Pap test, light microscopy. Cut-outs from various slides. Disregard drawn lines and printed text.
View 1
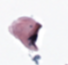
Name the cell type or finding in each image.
Interpretation: keratotic change.
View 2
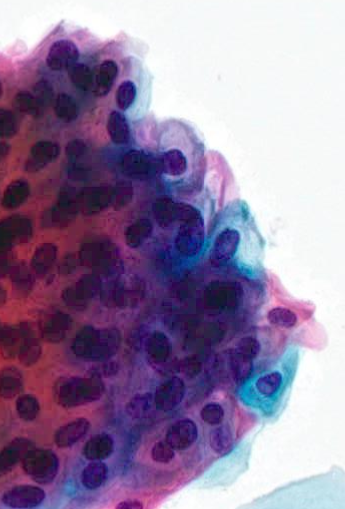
Read as ASC-US.
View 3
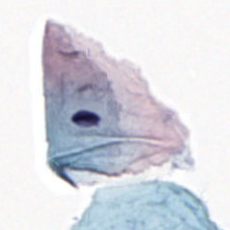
Seen here: superficial squamous cell(s) (category: normal cellular component).
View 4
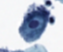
The finding here is Gardnerella vaginalis (shift in flora suggestive of bacterial vaginosis).
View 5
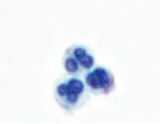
Polymorphonuclear neutrophil(s).
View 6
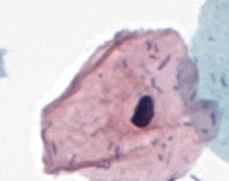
Superficial squamous cell(s).
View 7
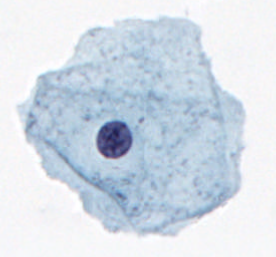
This shows intermediate squamous cell(s).
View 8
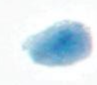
This shows Trichomonas vaginalis.